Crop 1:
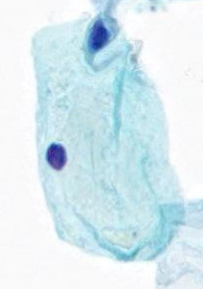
Papanicolaou-stained cervical cytology.
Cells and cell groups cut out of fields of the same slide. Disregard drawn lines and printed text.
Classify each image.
Interpretation: superficial squamous cell(s).
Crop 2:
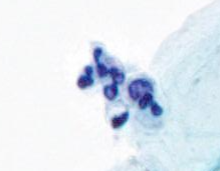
The finding here is polymorphonuclear neutrophil(s).
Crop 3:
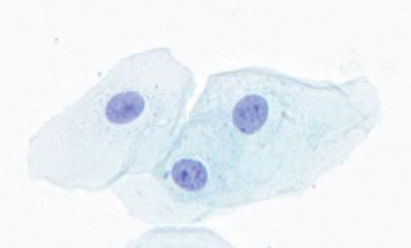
Interpretation: intermediate squamous cell(s).
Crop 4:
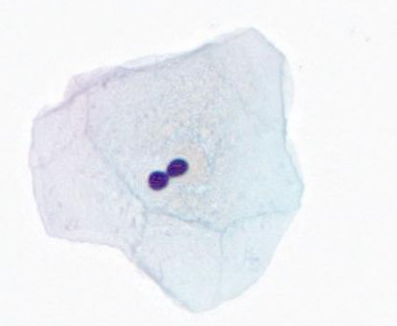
Interpretation: superficial squamous cell(s).
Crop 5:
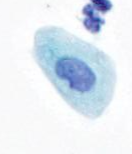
Read as squamous metaplasia.